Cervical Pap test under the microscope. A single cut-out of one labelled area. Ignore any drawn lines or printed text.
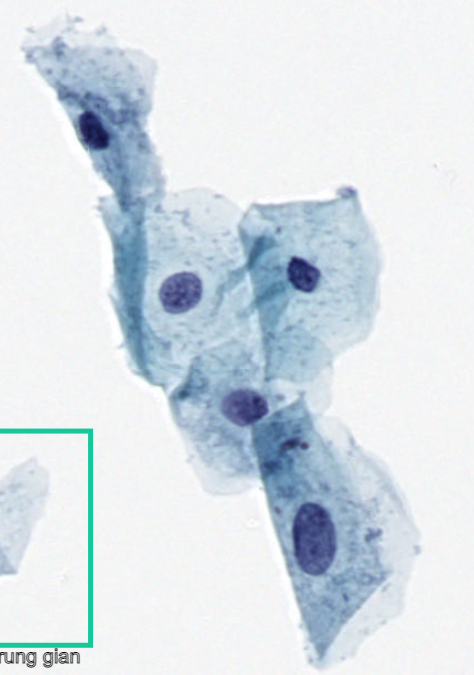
Finding: intermediate squamous cell(s)
Category: normal cellular component